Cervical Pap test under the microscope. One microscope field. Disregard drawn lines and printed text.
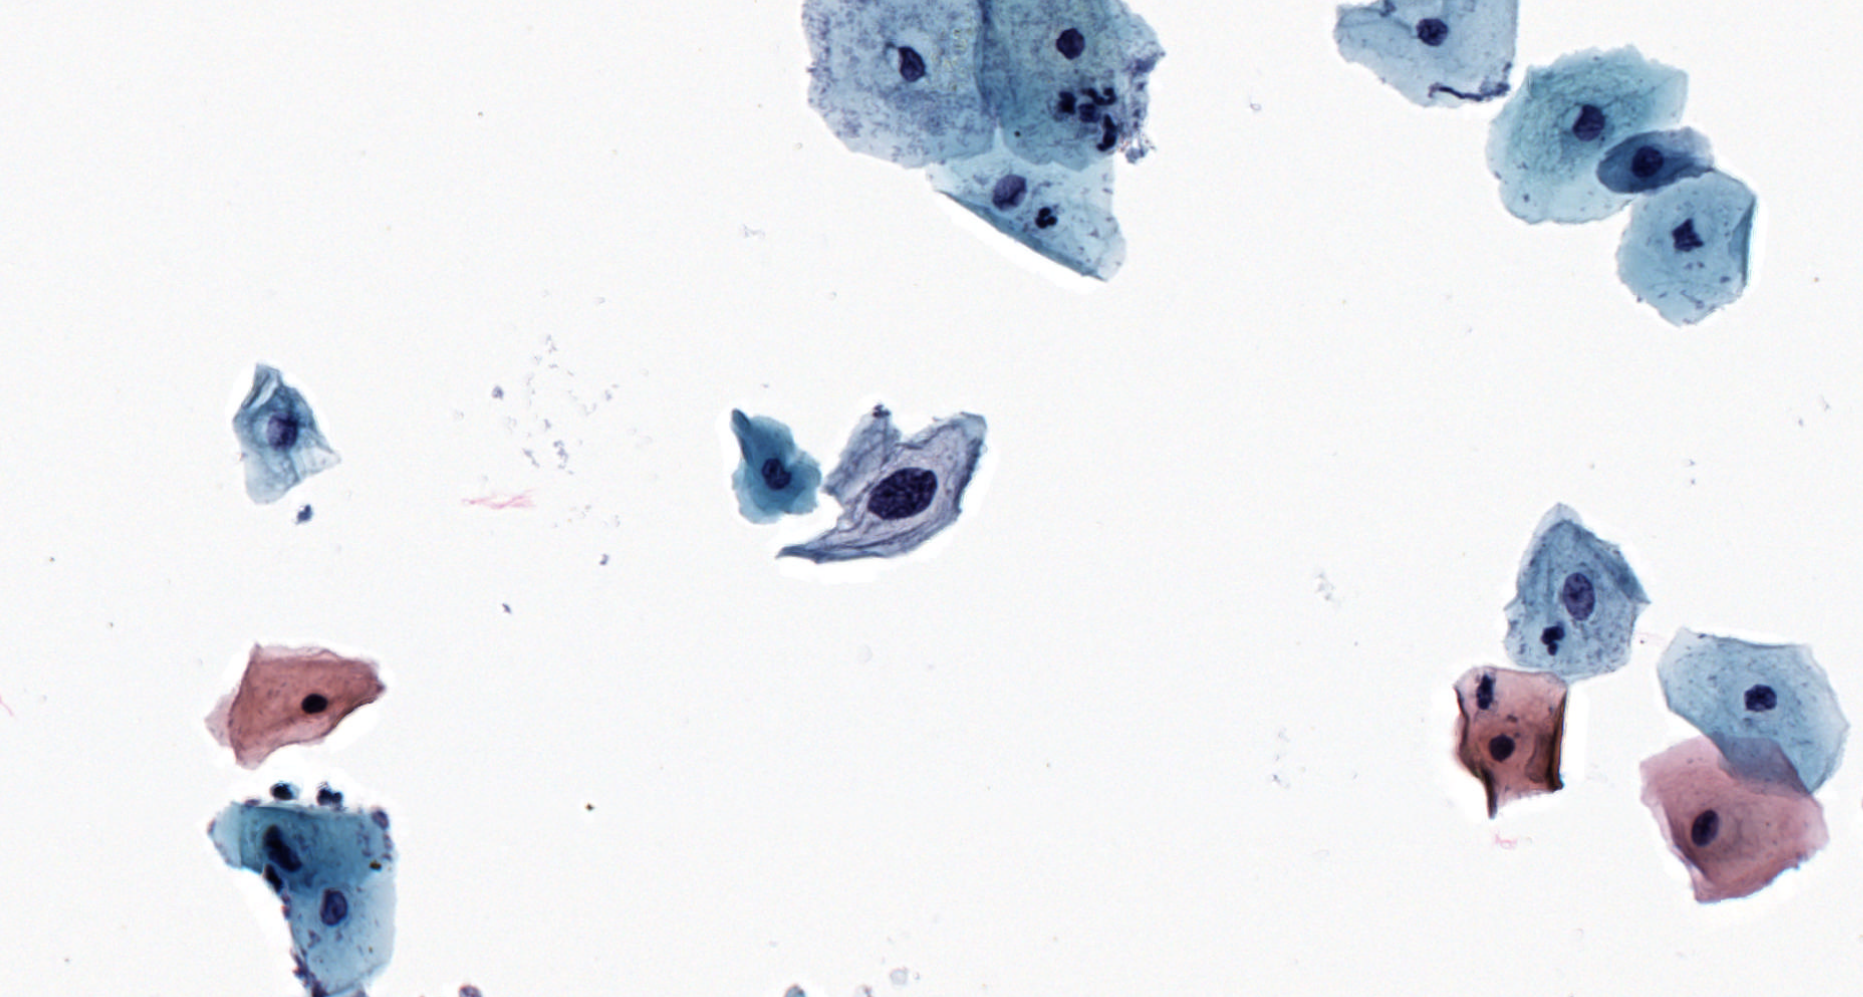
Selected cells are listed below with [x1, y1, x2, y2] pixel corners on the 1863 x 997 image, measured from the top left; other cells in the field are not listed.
- [177, 597, 399, 782]: superficial squamous cell(s)
- [1406, 628, 1613, 830]: superficial squamous cell(s)